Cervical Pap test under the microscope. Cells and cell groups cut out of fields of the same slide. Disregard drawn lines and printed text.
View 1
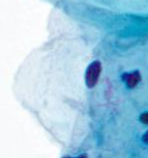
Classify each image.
Interpretation: superficial squamous cell(s).
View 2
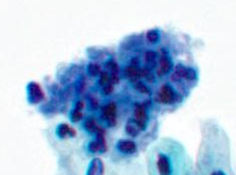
Interpretation: polymorphonuclear neutrophil(s).
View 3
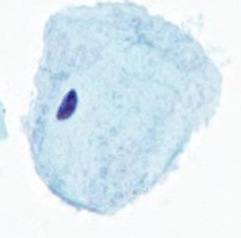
Superficial squamous cell(s).